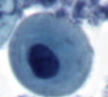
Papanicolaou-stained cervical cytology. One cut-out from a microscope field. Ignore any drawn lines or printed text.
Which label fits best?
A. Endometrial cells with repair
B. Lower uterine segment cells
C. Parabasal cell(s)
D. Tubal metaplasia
C. Parabasal cell(s)